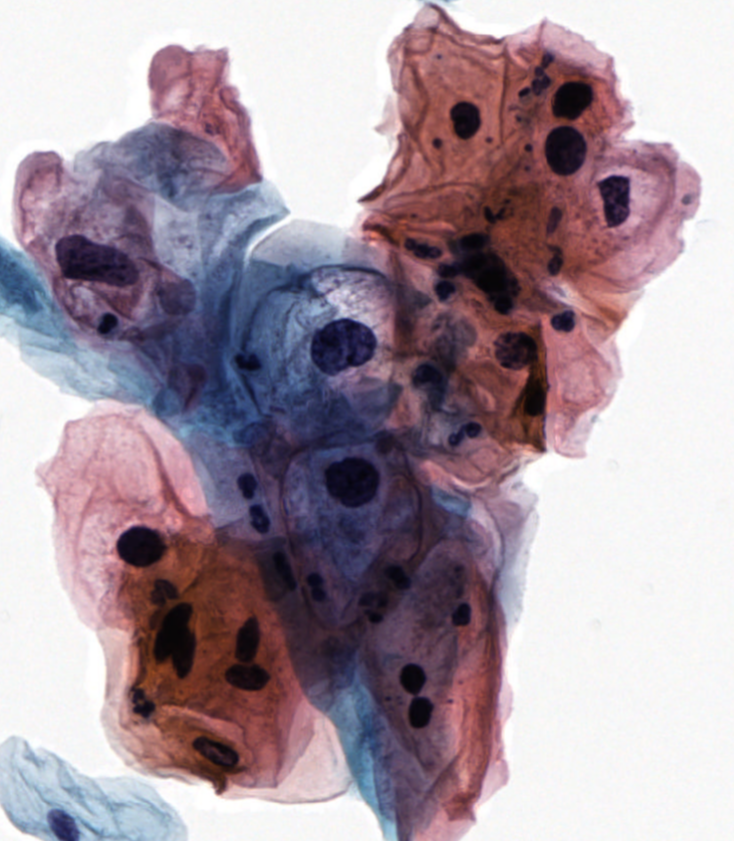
Pap test, light microscopy.
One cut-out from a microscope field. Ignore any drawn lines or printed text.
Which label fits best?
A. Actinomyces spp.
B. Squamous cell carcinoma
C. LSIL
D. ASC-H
C. LSIL